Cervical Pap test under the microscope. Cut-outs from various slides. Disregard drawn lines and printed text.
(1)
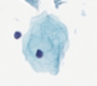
Seen here: intermediate squamous cell(s) (category: normal cellular component).
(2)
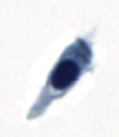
Endocervical cell(s).